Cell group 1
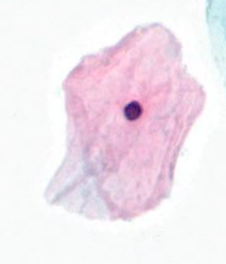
Papanicolaou-stained cervical cytology.
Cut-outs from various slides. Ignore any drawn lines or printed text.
Superficial squamous cell(s). Category: normal cellular component.
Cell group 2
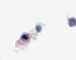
Trichomonas vaginalis.
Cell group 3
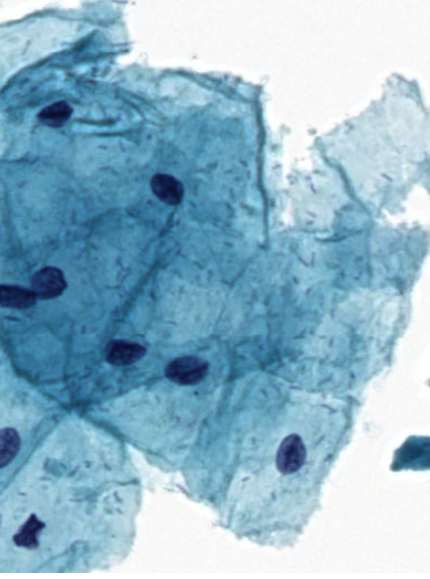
Interpretation: intermediate squamous cell(s).
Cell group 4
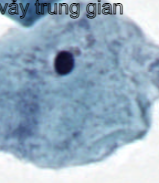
This shows superficial squamous cell(s).
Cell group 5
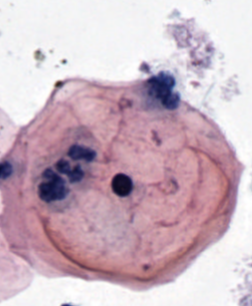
The finding here is superficial squamous cell(s).